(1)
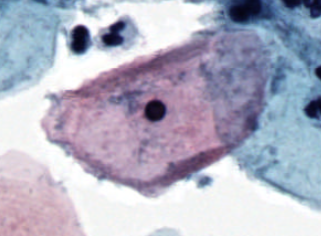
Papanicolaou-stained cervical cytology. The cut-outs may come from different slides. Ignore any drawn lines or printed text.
Seen here: superficial squamous cell(s) (category: normal cellular component).
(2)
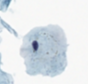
This shows superficial squamous cell(s).
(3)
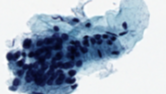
This shows endocervical cell(s).